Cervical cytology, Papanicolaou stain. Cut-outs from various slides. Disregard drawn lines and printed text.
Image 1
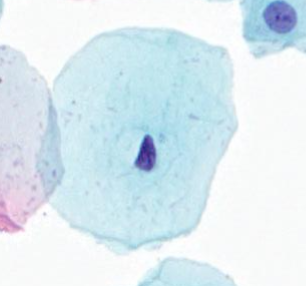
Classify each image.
Intermediate squamous cell(s).
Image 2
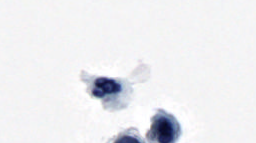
Read as neutrophil(s).
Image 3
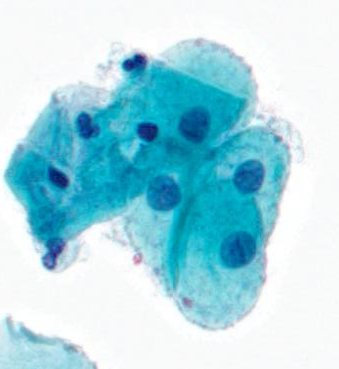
The finding here is intermediate squamous cell(s).
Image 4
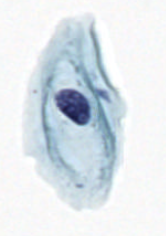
Intermediate squamous cell(s). Category: normal cellular component.
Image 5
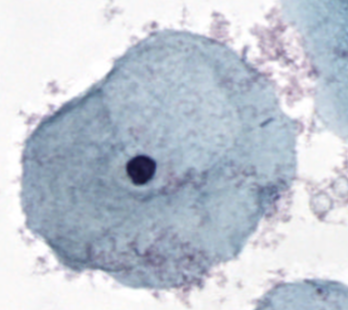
Superficial squamous cell(s).
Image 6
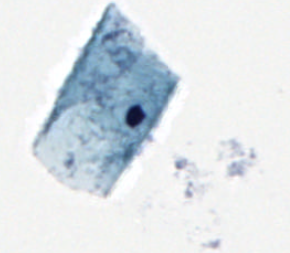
This shows superficial squamous cell(s).